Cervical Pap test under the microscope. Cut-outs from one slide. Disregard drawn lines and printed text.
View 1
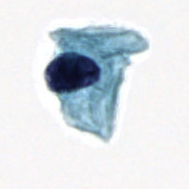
Interpretation: intermediate squamous cell(s).
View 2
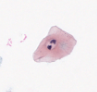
Read as keratotic change.
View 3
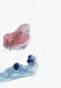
Seen here: superficial squamous cell(s) (category: normal cellular component).
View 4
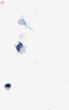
This shows polymorphonuclear neutrophil(s).